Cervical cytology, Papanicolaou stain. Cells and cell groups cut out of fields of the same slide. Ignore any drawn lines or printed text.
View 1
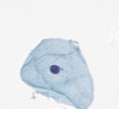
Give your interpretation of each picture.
Intermediate squamous cell(s). Category: normal cellular component.
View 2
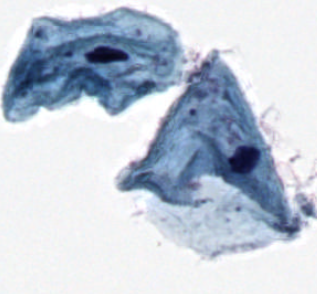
Read as superficial squamous cell(s).
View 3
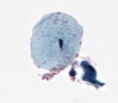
This shows intermediate squamous cell(s).
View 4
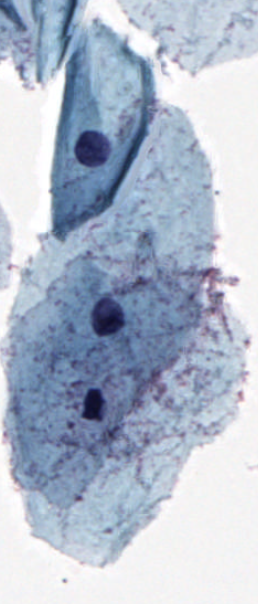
Intermediate squamous cell(s). Category: normal cellular component.
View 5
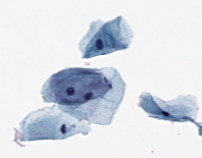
Interpretation: intermediate squamous cell(s).
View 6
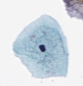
This shows intermediate squamous cell(s).
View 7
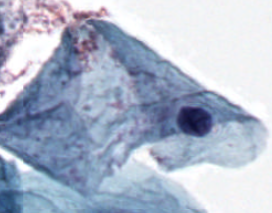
Read as intermediate squamous cell(s).
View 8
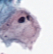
Interpretation: superficial squamous cell(s).